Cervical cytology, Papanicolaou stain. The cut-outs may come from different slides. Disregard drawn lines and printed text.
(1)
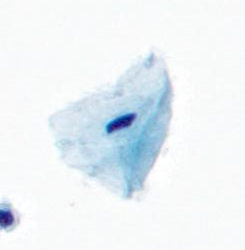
Interpretation: superficial squamous cell(s).
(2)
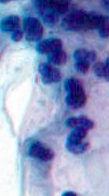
This shows neutrophil(s).
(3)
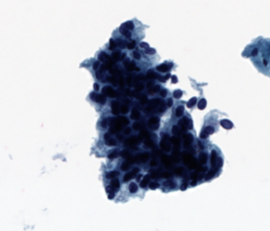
Read as HSIL.